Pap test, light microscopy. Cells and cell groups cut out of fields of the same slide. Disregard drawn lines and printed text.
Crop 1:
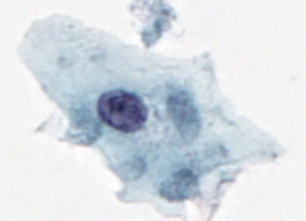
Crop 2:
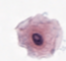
Crop 1: intermediate squamous cell(s)
Crop 2: intermediate squamous cell(s)